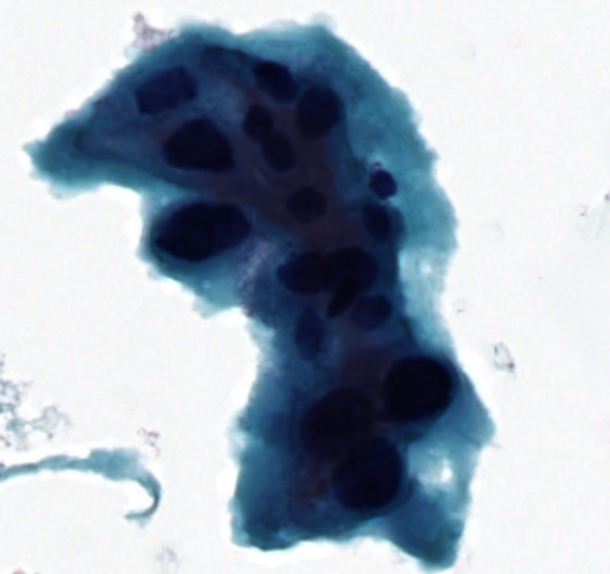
Cervical cytology, Papanicolaou stain.
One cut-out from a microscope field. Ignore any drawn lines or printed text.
Interpretation: high-grade squamous intraepithelial lesion (HSIL).